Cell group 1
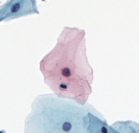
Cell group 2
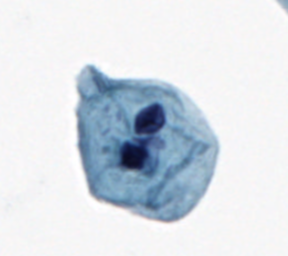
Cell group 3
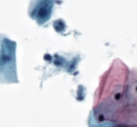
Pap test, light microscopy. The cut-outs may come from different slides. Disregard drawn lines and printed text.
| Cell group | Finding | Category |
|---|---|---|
| 1 | superficial squamous cell(s) | normal cellular component |
| 2 | intermediate squamous cell(s) | normal cellular component |
| 3 | Trichomonas vaginalis | organism |